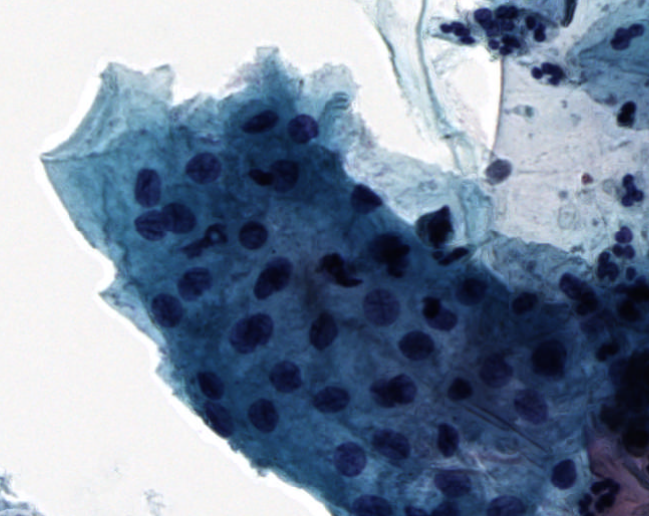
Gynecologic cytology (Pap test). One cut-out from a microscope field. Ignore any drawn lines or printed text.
{"finding": "intermediate squamous cell(s)", "category": "normal cellular component"}